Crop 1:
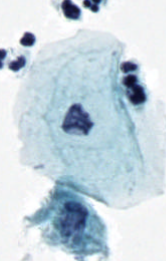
Papanicolaou-stained cervical cytology.
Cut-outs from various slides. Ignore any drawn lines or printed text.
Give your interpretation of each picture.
This shows intermediate squamous cell(s).
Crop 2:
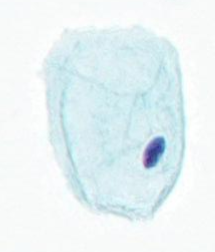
Read as superficial squamous cell(s).
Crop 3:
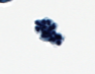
The finding here is polymorphonuclear neutrophil(s).